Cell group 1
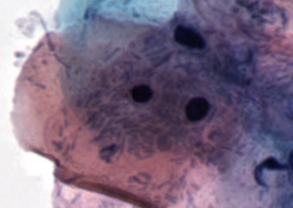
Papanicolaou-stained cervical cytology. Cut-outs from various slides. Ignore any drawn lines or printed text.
Superficial squamous cell(s). Category: normal cellular component.
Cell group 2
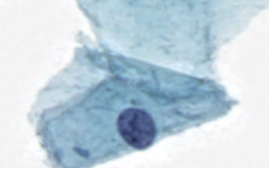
Seen here: intermediate squamous cell(s) (category: normal cellular component).
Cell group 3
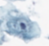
The finding here is squamous cell(s) with a perinuclear halo.
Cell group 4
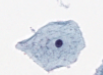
Intermediate squamous cell(s). Category: normal cellular component.
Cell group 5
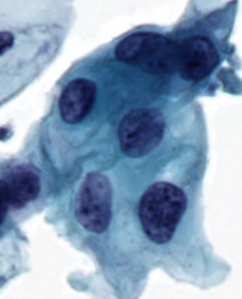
Read as ASC-H.
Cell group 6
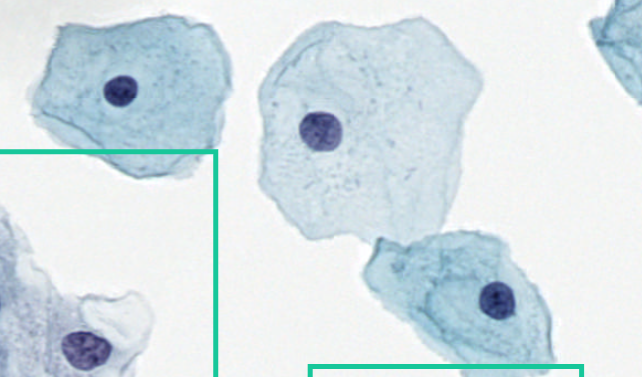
Seen here: intermediate squamous cell(s) (category: normal cellular component).